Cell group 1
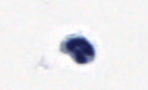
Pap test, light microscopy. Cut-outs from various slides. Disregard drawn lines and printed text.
Finding: neutrophil(s)
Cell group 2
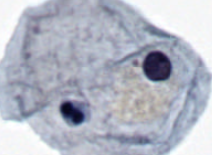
Finding: superficial squamous cell(s)
Category: normal cellular component
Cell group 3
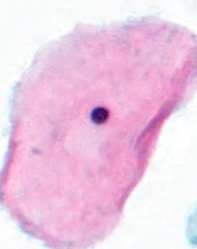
Finding: superficial squamous cell(s)
Category: normal cellular component
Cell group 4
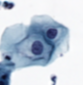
Finding: LSIL
Category: epithelial cell abnormality, squamous